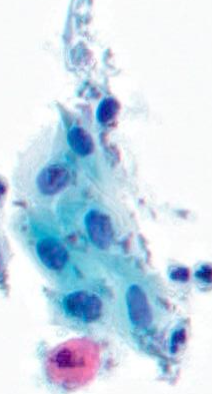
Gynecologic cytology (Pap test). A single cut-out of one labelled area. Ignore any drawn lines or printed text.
{"finding": "squamous metaplasia", "category": "non-neoplastic finding"}